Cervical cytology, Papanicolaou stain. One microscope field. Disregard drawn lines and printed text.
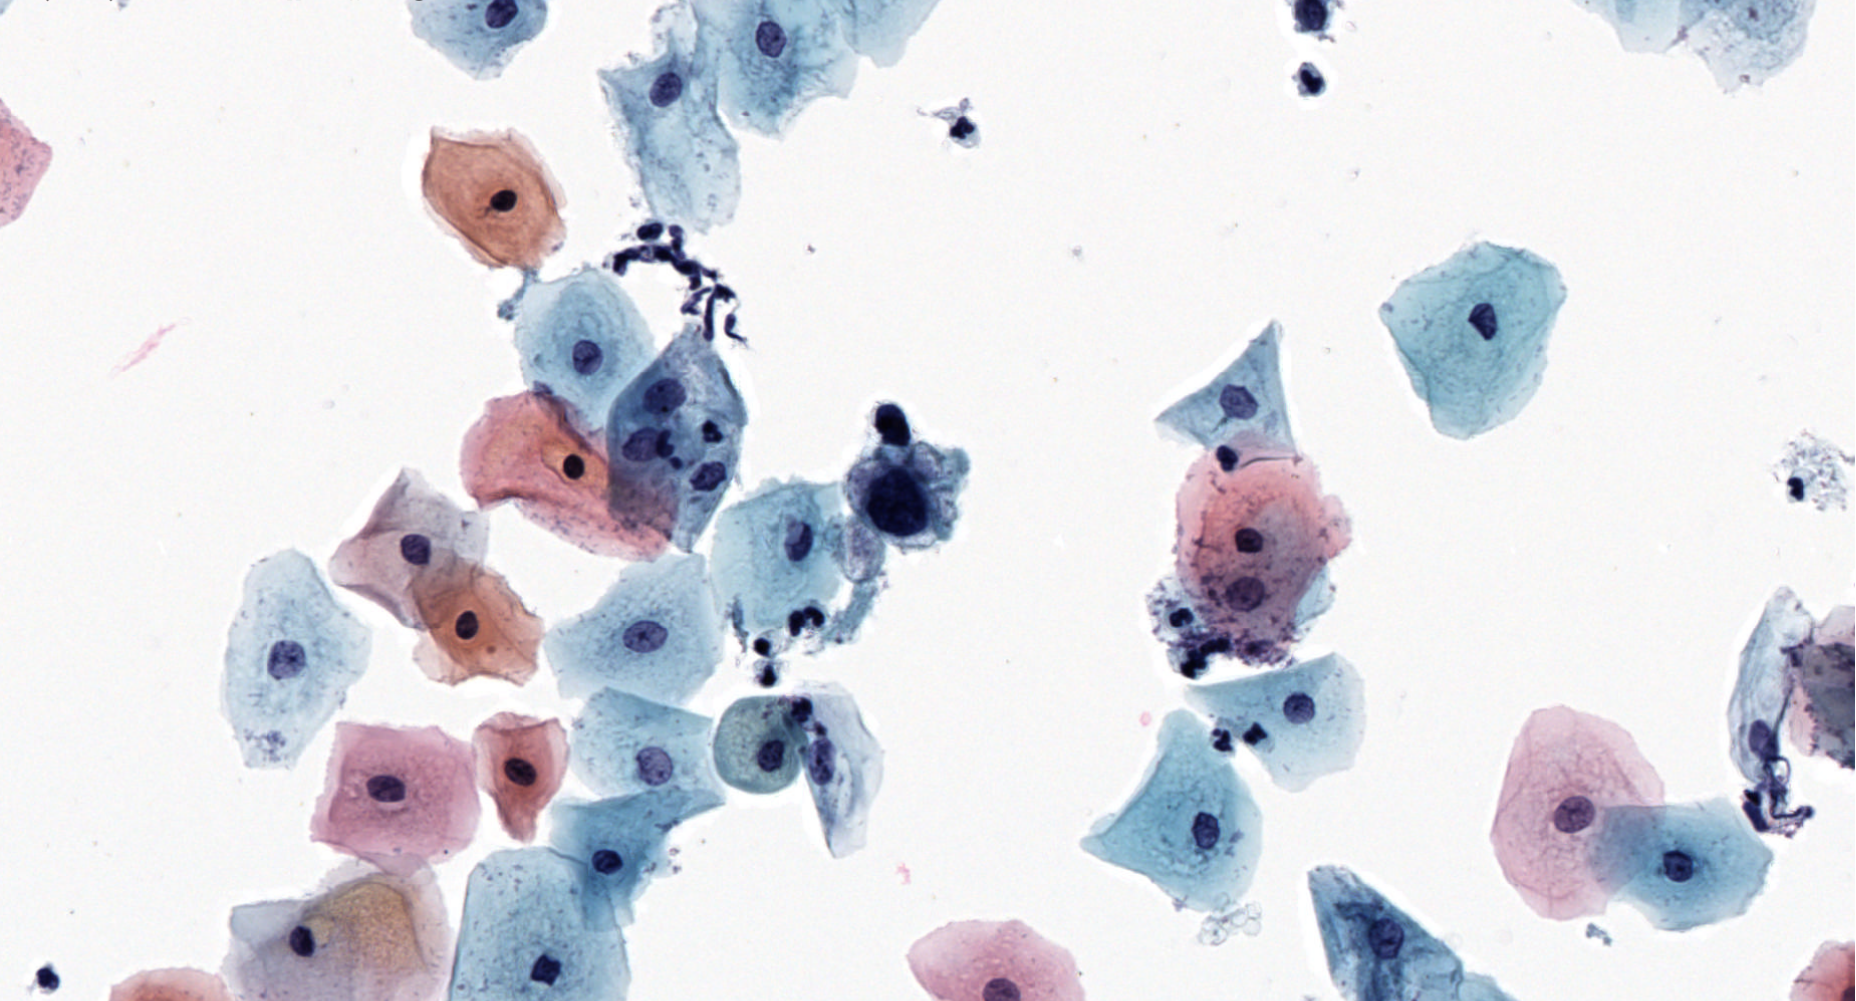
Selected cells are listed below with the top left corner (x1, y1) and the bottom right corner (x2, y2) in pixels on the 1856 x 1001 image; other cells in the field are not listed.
1. Superficial squamous cell(s): x1=383, y1=101, x2=583, y2=304
2. ASC-US: x1=398, y1=536, x2=563, y2=705
3. ASC-US: x1=445, y1=695, x2=581, y2=847
4. Superficial squamous cell(s): x1=453, y1=390, x2=710, y2=572
5. High-grade squamous intraepithelial lesion (HSIL): x1=817, y1=388, x2=1011, y2=566